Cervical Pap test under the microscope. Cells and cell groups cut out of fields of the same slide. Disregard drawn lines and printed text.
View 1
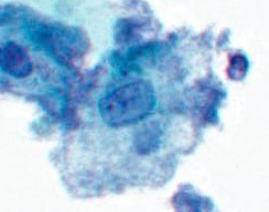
The finding here is LSIL.
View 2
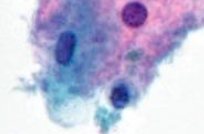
Atypical squamous cells of undetermined significance (ASC-US).
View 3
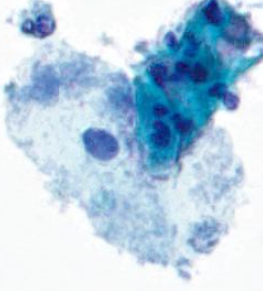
Read as atypical squamous cells of undetermined significance (ASC-US).
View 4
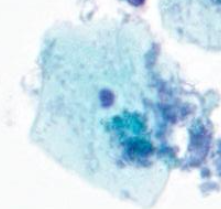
Shift in flora suggestive of bacterial vaginosis. Category: organism.
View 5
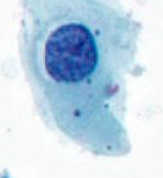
Interpretation: LSIL.
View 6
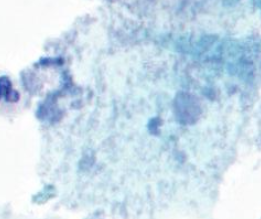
Shift in flora suggestive of bacterial vaginosis.